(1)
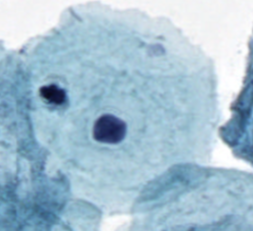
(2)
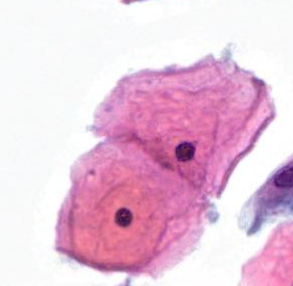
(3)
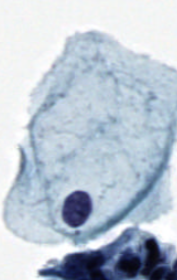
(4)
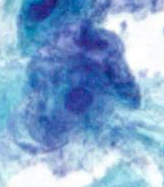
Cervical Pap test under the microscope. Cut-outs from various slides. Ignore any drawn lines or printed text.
Image 1: superficial squamous cell(s)
Image 2: superficial squamous cell(s)
Image 3: intermediate squamous cell(s)
Image 4: Gardnerella vaginalis